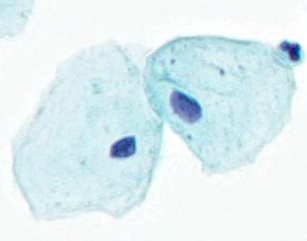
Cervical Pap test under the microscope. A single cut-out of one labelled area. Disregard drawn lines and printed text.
The finding here is intermediate squamous cell(s).